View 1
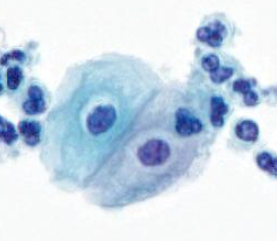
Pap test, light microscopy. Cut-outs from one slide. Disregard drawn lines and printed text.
Interpretation: intermediate squamous cell(s).
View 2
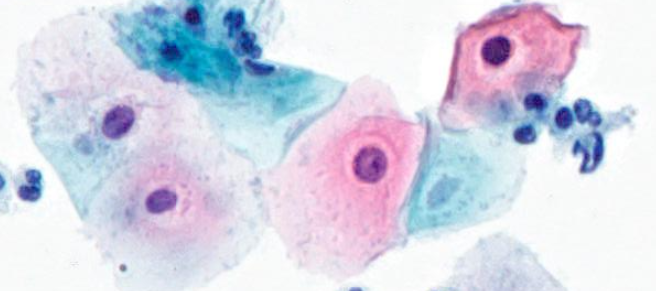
This shows superficial squamous cell(s).